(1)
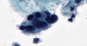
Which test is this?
Pap test, light microscopy.
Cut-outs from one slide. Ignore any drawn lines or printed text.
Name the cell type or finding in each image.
Atypical glandular cells, not otherwise specified (AGC-NOS).
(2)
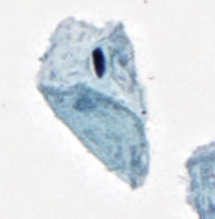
This shows intermediate squamous cell(s).
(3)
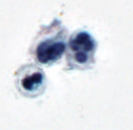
The finding here is neutrophil(s).
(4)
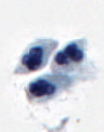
The finding here is neutrophil(s).